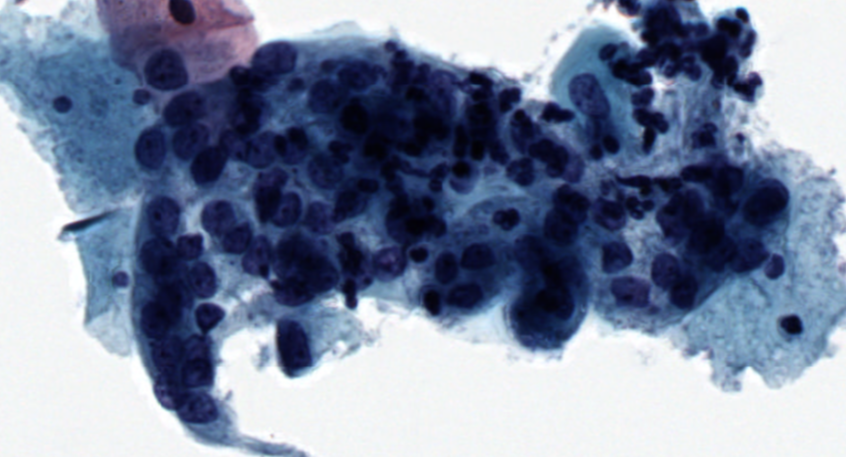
Cervical Pap test under the microscope.
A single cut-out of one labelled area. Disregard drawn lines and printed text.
The finding here is endocervical cell(s).